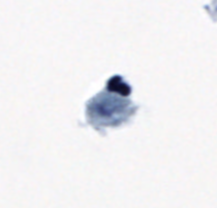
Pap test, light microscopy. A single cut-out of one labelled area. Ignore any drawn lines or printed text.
Interpretation: Trichomonas vaginalis.